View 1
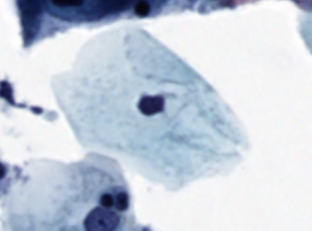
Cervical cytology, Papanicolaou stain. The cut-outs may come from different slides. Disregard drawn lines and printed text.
Finding: superficial squamous cell(s)
Category: normal cellular component
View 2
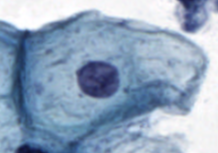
Finding: intermediate squamous cell(s)
Category: normal cellular component
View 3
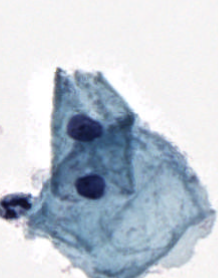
Finding: intermediate squamous cell(s)
Category: normal cellular component